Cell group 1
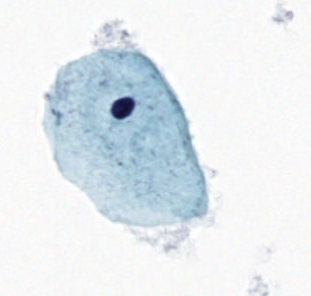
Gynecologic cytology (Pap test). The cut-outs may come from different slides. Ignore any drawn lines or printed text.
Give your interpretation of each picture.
This shows superficial squamous cell(s).
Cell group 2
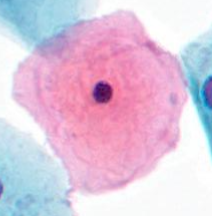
The finding here is superficial squamous cell(s).
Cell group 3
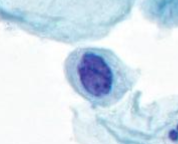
Read as ASC-H.
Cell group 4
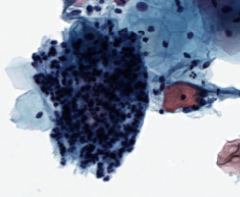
This shows neutrophil(s).
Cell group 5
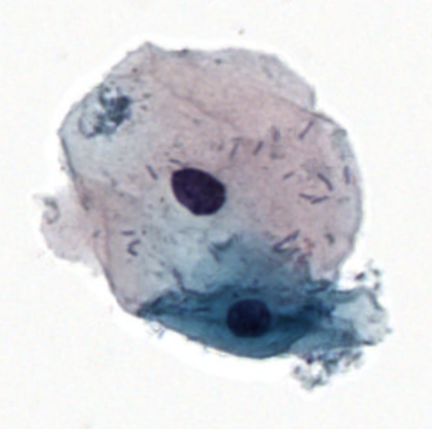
Superficial squamous cell(s). Category: normal cellular component.
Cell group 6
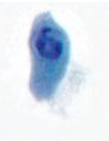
Squamous metaplasia.